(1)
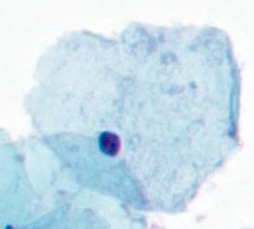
Gynecologic cytology (Pap test).
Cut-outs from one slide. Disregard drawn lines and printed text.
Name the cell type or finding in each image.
This shows superficial squamous cell(s).
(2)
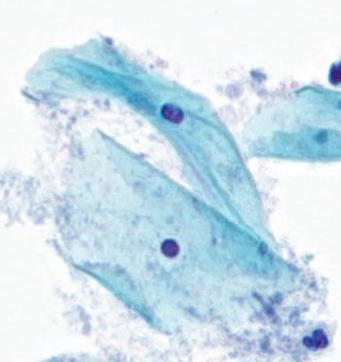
Superficial squamous cell(s). Category: normal cellular component.
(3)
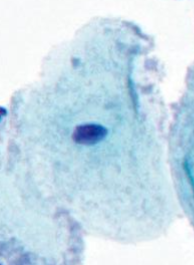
Seen here: intermediate squamous cell(s) (category: normal cellular component).
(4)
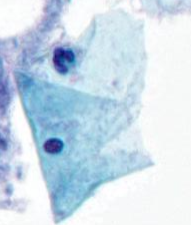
Interpretation: Gardnerella vaginalis (shift in flora suggestive of bacterial vaginosis).